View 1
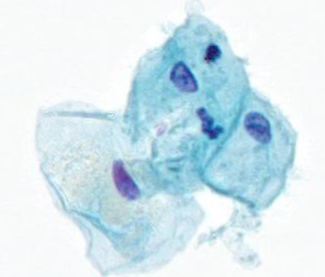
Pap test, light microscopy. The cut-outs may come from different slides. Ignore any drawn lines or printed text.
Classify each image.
Seen here: intermediate squamous cell(s) (category: normal cellular component).
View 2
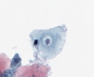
Interpretation: squamous cell(s) with a perinuclear halo.
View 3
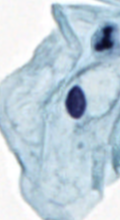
Intermediate squamous cell(s).
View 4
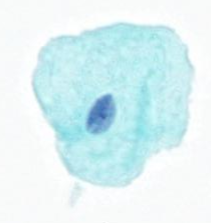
Interpretation: intermediate squamous cell(s).
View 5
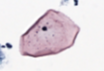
Interpretation: superficial squamous cell(s).